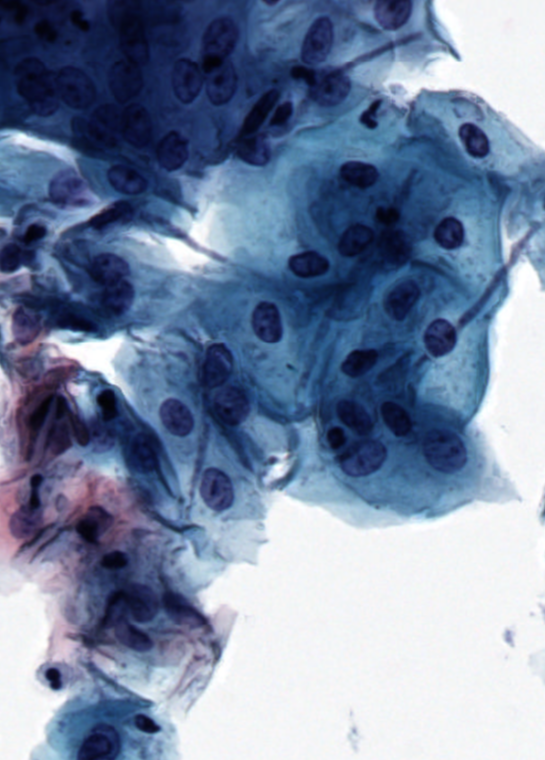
Papanicolaou-stained cervical cytology.
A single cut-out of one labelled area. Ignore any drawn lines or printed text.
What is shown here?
Seen here: Candida spp. (category: organism).